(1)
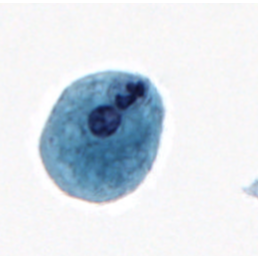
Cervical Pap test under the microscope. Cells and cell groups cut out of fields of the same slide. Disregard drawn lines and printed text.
Finding: squamous metaplasia
Category: non-neoplastic finding
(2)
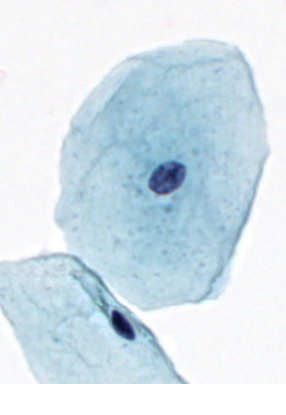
Finding: intermediate squamous cell(s)
Category: normal cellular component
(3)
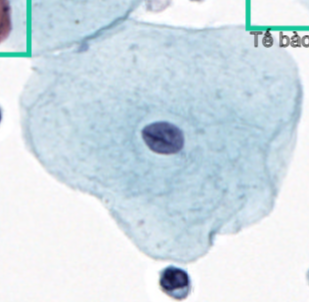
Finding: intermediate squamous cell(s)
Category: normal cellular component
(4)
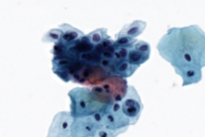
Finding: low-grade squamous intraepithelial lesion (LSIL)
Category: epithelial cell abnormality, squamous